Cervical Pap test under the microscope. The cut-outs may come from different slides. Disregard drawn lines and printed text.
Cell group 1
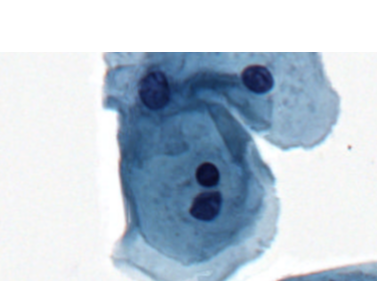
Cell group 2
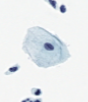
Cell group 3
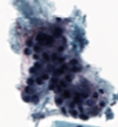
Cell group 1: intermediate squamous cell(s)
Cell group 2: intermediate squamous cell(s)
Cell group 3: endocervical cell(s)